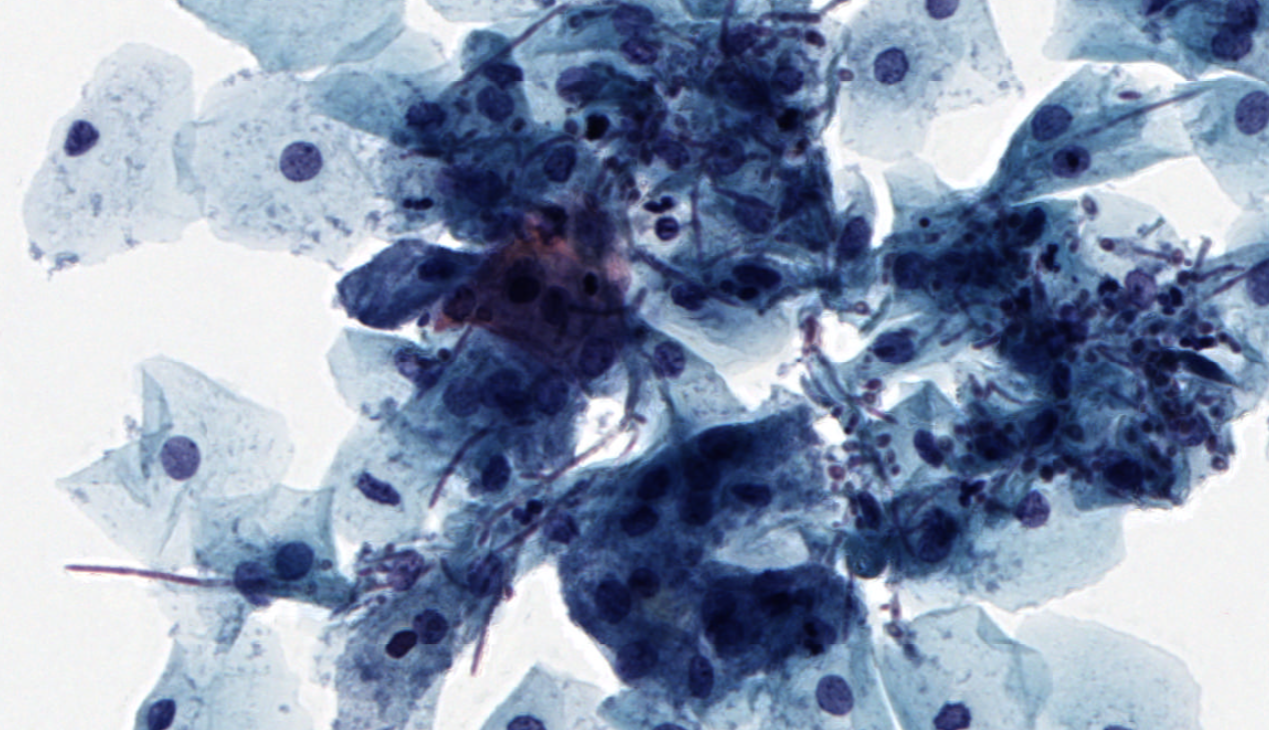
Papanicolaou-stained cervical cytology.
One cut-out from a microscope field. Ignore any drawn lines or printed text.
{"finding": "Candida spp.", "category": "organism"}